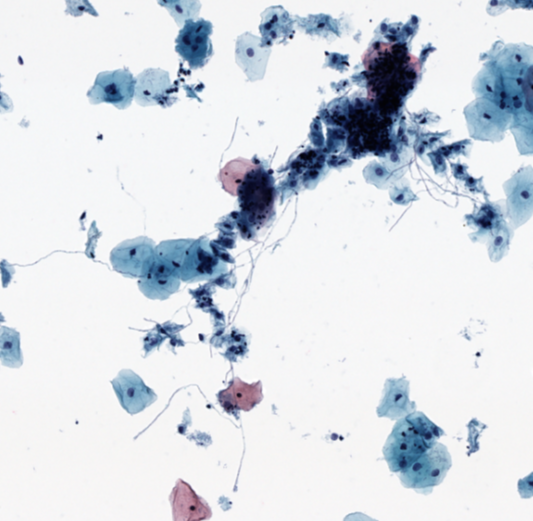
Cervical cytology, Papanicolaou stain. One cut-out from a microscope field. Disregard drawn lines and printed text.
Candida spp. Category: organism.